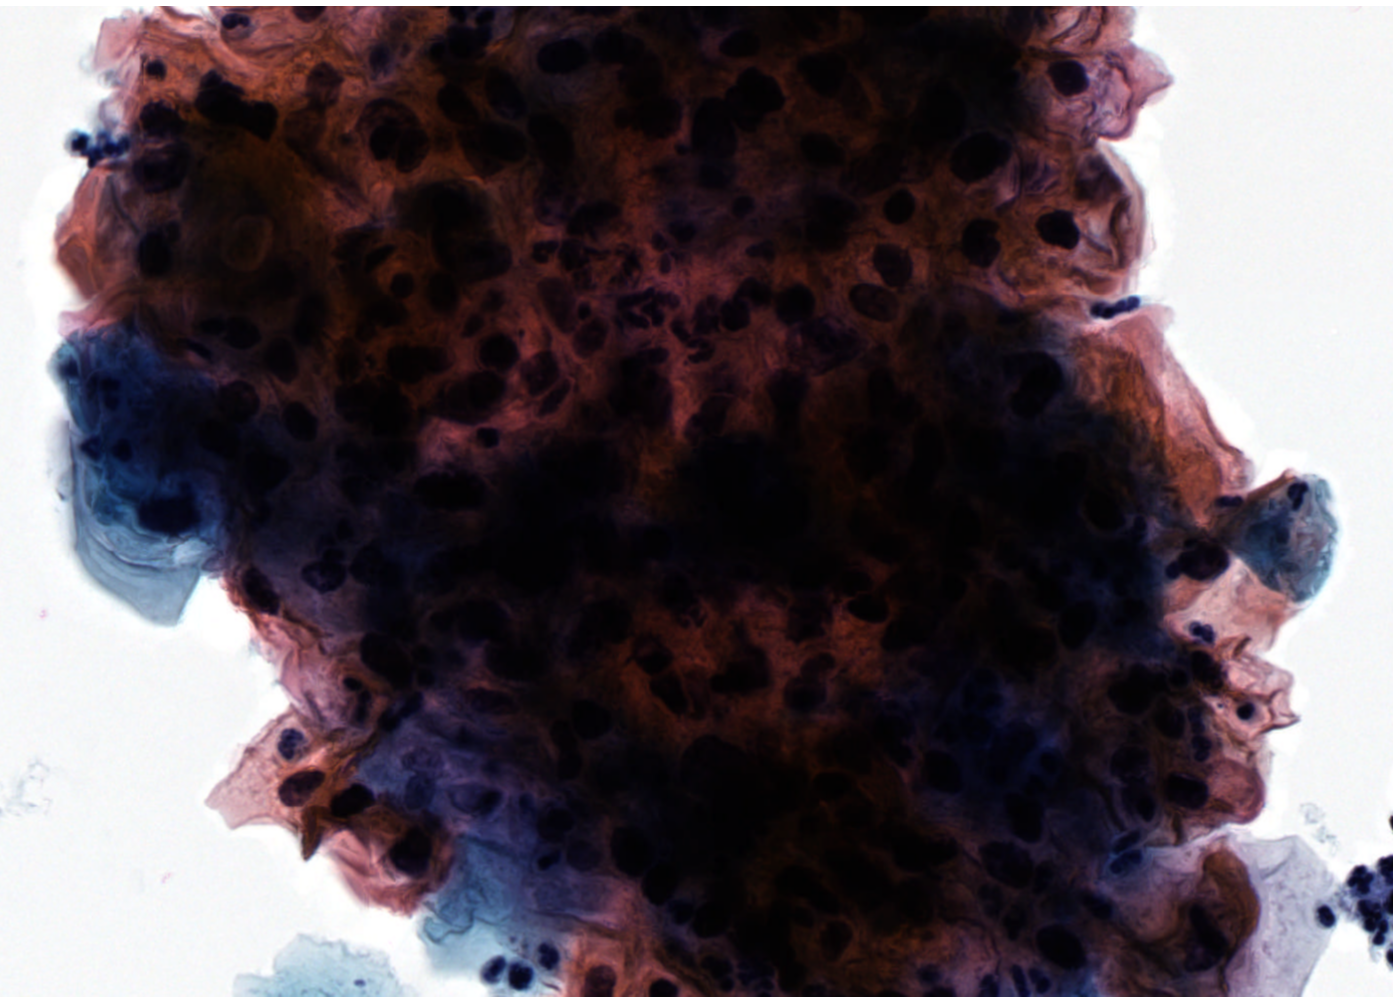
Gynecologic cytology (Pap test).
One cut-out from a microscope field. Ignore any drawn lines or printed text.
Finding: low-grade squamous intraepithelial lesion (LSIL)
Category: epithelial cell abnormality, squamous